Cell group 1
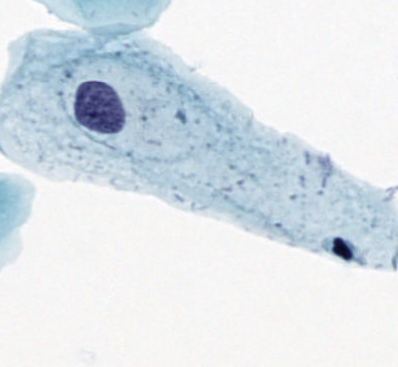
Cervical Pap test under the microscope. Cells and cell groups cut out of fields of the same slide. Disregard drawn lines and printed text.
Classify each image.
This shows intermediate squamous cell(s).
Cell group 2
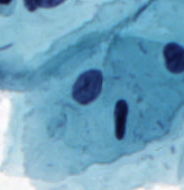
Intermediate squamous cell(s). Category: normal cellular component.